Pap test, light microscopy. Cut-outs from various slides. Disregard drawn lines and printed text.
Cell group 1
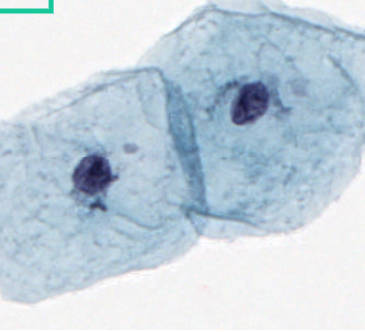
The finding here is intermediate squamous cell(s).
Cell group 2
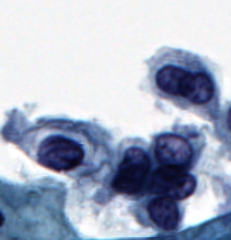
This shows high-grade squamous intraepithelial lesion (HSIL).
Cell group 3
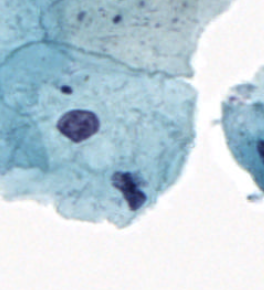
This shows intermediate squamous cell(s).
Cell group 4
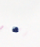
This shows neutrophil(s).
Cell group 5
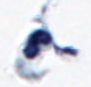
Interpretation: neutrophil(s).
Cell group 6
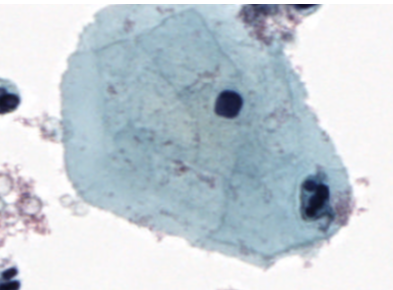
Superficial squamous cell(s).